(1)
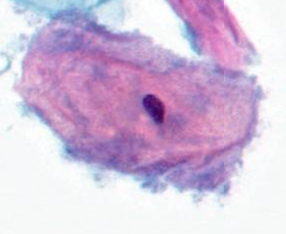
Gynecologic cytology (Pap test).
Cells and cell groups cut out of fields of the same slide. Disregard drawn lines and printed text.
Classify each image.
Gardnerella vaginalis (shift in flora suggestive of bacterial vaginosis).
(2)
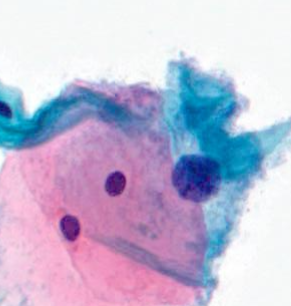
Seen here: superficial squamous cell(s) (category: normal cellular component).
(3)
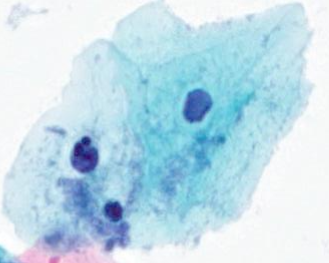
The finding here is intermediate squamous cell(s).
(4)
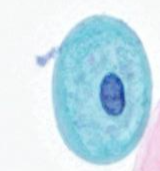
Interpretation: parabasal cell(s).
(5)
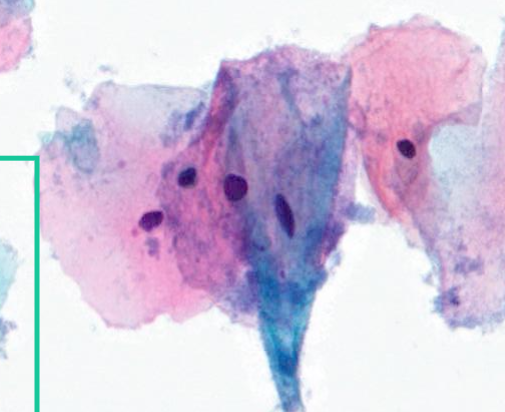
This shows superficial squamous cell(s).
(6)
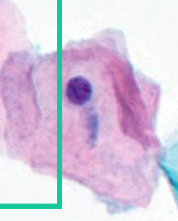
Read as superficial squamous cell(s).